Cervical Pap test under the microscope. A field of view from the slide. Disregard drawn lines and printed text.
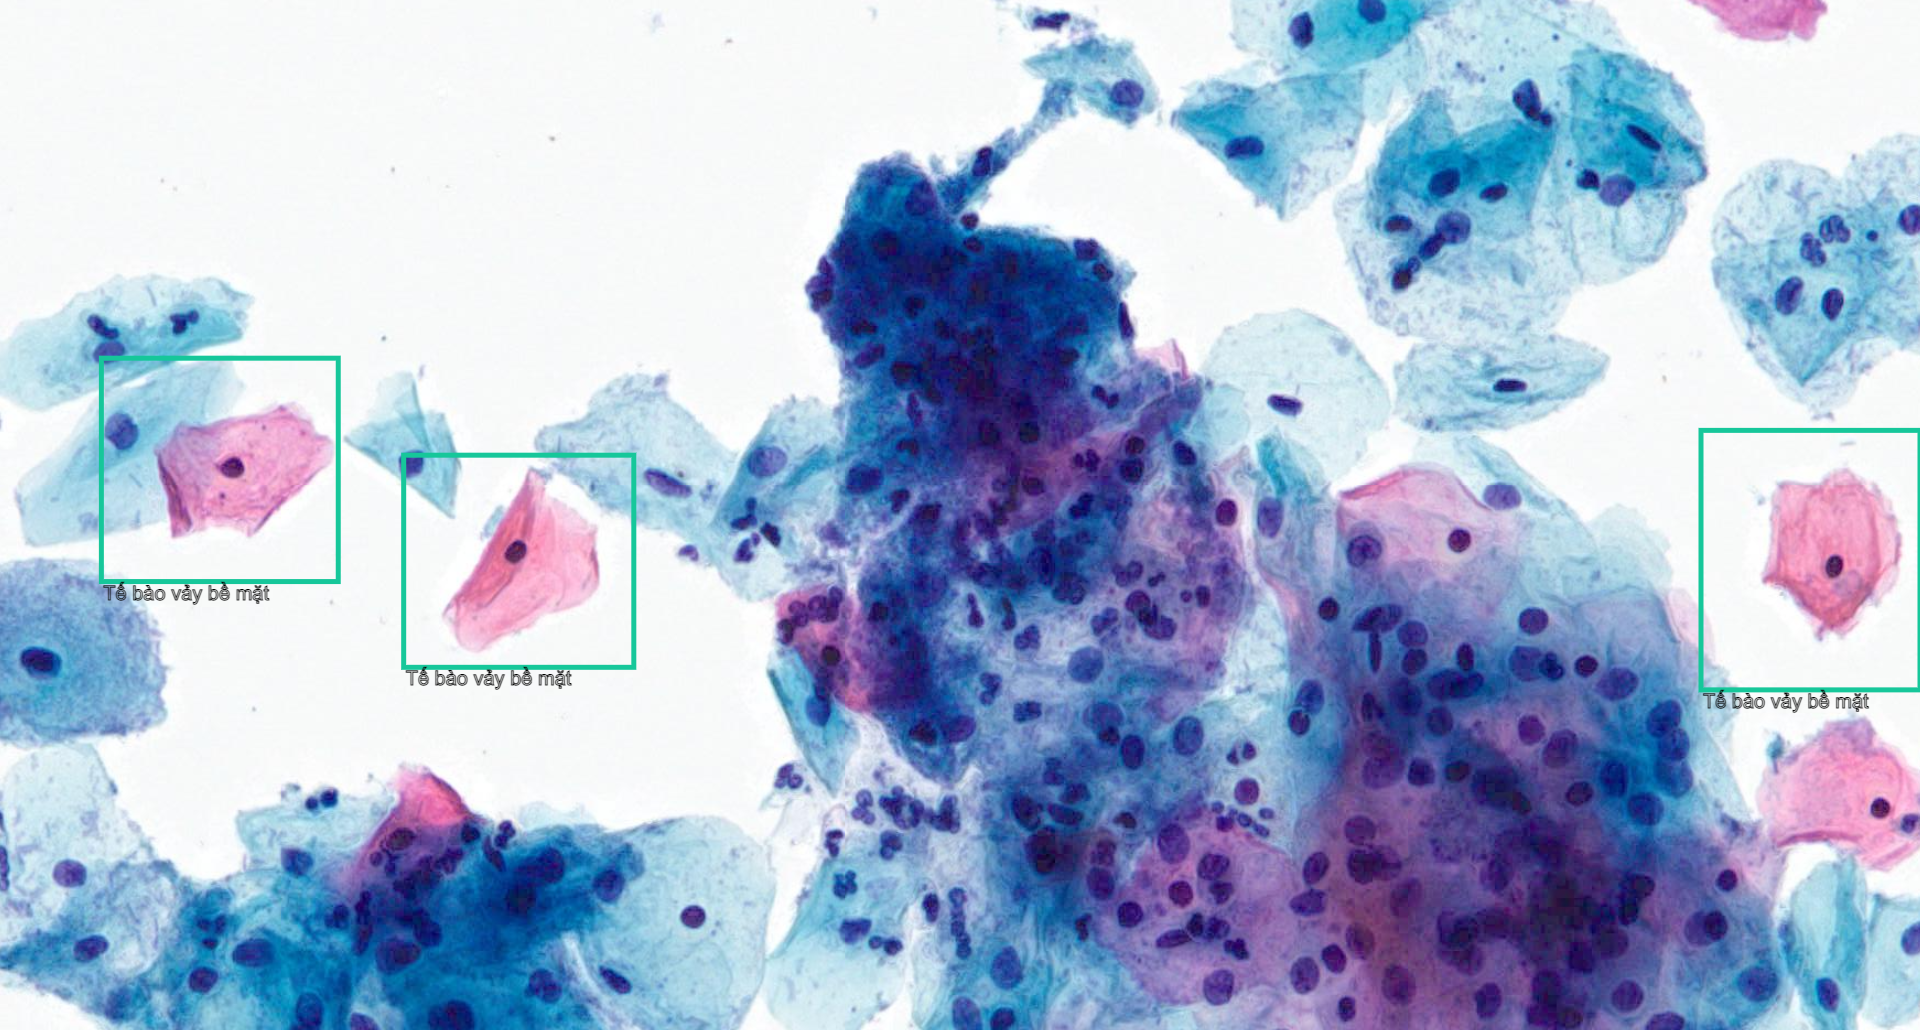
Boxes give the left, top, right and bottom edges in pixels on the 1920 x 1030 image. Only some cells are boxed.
1. Superficial squamous cell(s): left=101, top=358, right=338, bottom=582
2. Superficial squamous cell(s): left=141, top=386, right=369, bottom=546
3. Superficial squamous cell(s): left=404, top=455, right=634, bottom=667
4. Superficial squamous cell(s): left=425, top=488, right=618, bottom=652
5. Shift in flora suggestive of bacterial vaginosis: left=805, top=152, right=1133, bottom=462
6. Superficial squamous cell(s): left=1395, top=322, right=1631, bottom=460
7. Superficial squamous cell(s): left=1701, top=430, right=1920, bottom=690
8. Superficial squamous cell(s): left=1735, top=459, right=1918, bottom=655